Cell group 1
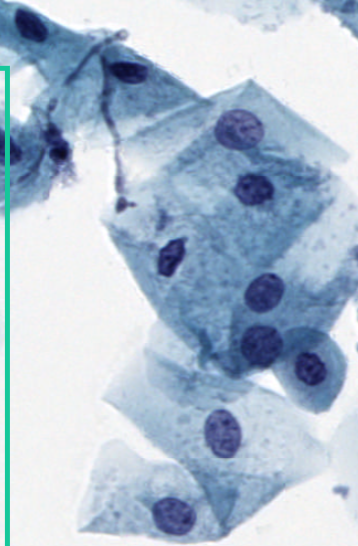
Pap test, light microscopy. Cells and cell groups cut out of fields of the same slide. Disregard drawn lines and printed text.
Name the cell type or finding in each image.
Fungal organisms morphologically consistent with Candida spp.
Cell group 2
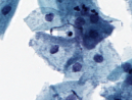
The finding here is fungal organisms morphologically consistent with Candida spp.
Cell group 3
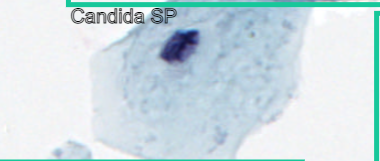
This shows superficial squamous cell(s).
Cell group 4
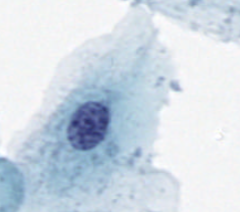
This shows intermediate squamous cell(s).
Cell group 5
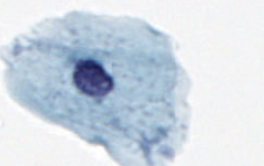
Seen here: intermediate squamous cell(s) (category: normal cellular component).
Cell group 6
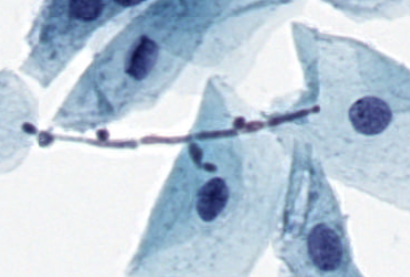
Fungal organisms morphologically consistent with Candida spp.